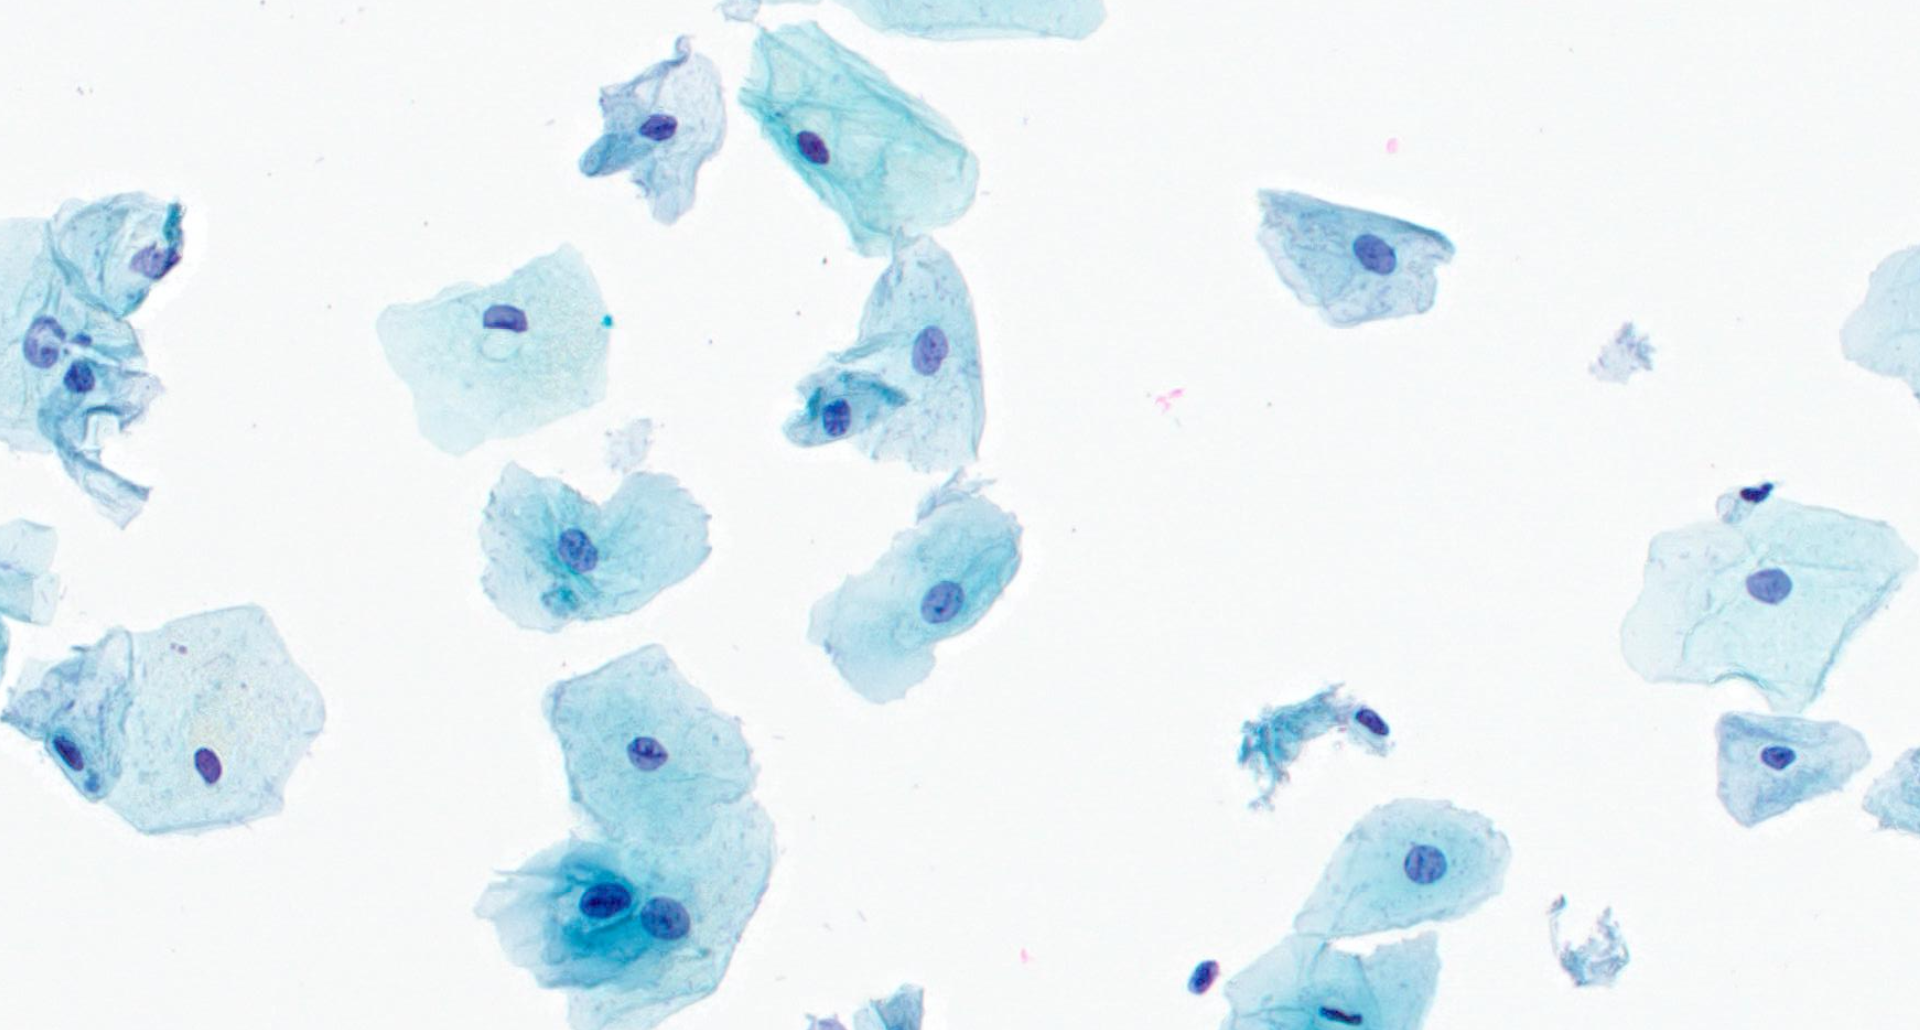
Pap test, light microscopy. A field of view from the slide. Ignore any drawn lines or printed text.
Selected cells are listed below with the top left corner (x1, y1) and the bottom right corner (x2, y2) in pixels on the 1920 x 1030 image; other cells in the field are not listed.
1. Intermediate squamous cell(s): x1=18, y1=593, x2=356, y2=868
2. Intermediate squamous cell(s): x1=350, y1=205, x2=636, y2=462
3. Intermediate squamous cell(s): x1=440, y1=439, x2=740, y2=654
4. Intermediate squamous cell(s): x1=462, y1=642, x2=801, y2=1022
5. Intermediate squamous cell(s): x1=557, y1=24, x2=753, y2=234
6. Intermediate squamous cell(s): x1=724, y1=8, x2=1058, y2=471
7. Intermediate squamous cell(s): x1=789, y1=469, x2=1051, y2=721
8. Intermediate squamous cell(s): x1=1232, y1=173, x2=1464, y2=354
9. Intermediate squamous cell(s): x1=1263, y1=764, x2=1530, y2=963
10. Intermediate squamous cell(s): x1=1608, y1=435, x2=1915, y2=837